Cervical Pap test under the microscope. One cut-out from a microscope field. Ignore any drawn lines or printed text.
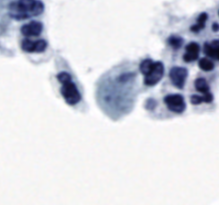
Interpretation: Trichomonas vaginalis.